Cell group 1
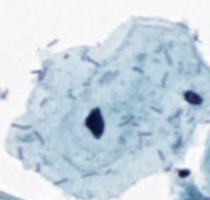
Cervical cytology, Papanicolaou stain.
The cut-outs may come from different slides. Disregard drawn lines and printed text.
Superficial squamous cell(s). Category: normal cellular component.
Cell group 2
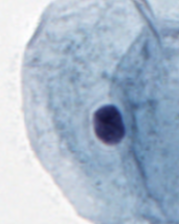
This shows intermediate squamous cell(s).
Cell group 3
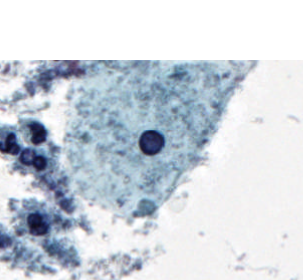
Superficial squamous cell(s). Category: normal cellular component.
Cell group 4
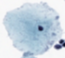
Interpretation: intermediate squamous cell(s).
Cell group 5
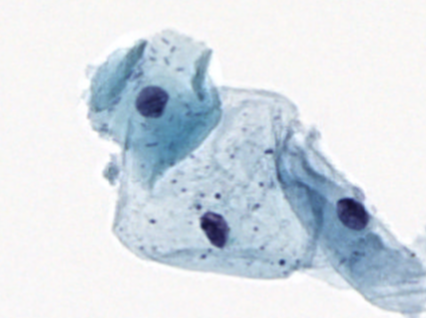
The finding here is intermediate squamous cell(s).